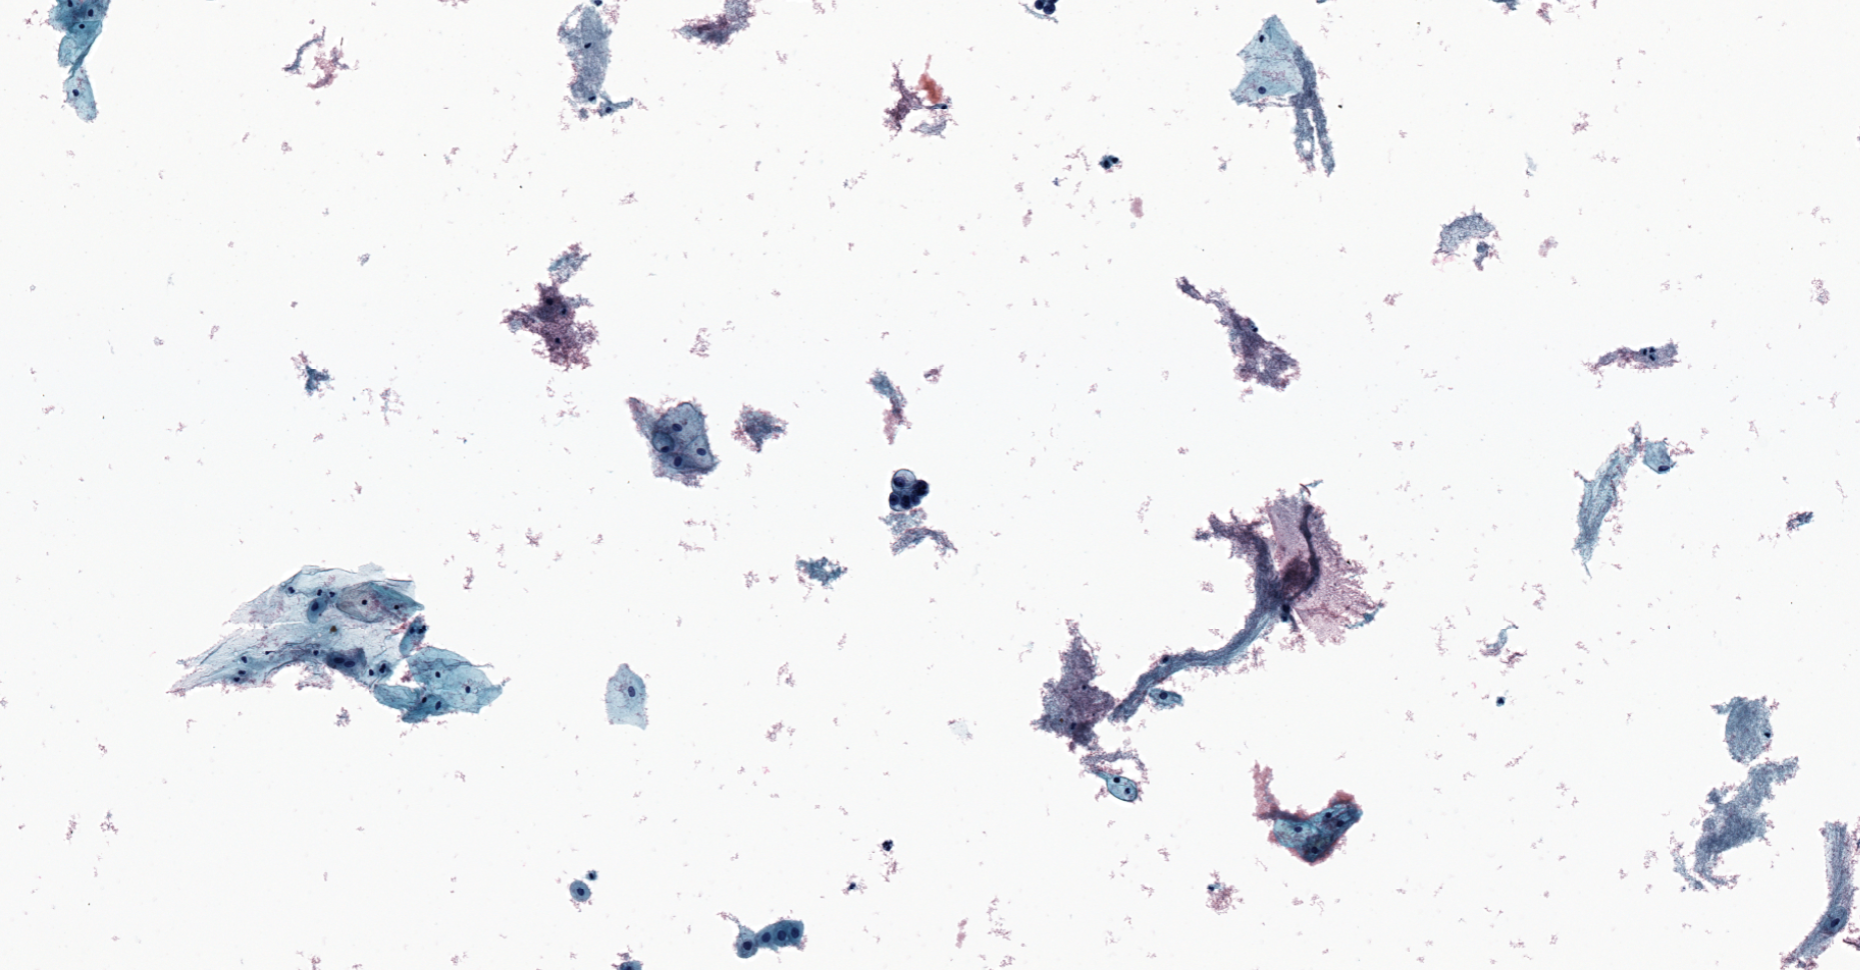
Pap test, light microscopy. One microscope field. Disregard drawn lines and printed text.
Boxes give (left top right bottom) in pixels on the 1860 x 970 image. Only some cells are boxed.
1. Squamous metaplasia: (298 599 373 698)
2. Basal cell(s): (551 849 624 931)
3. Squamous metaplasia: (710 891 818 956)